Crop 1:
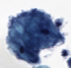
Papanicolaou-stained cervical cytology.
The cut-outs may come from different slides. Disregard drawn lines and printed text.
Shift in flora suggestive of bacterial vaginosis. Category: organism.
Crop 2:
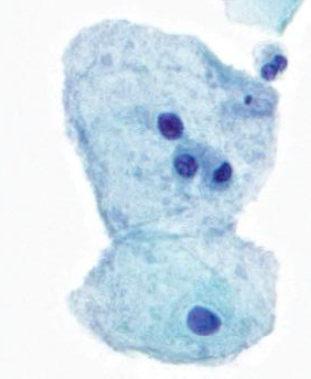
Read as intermediate squamous cell(s).
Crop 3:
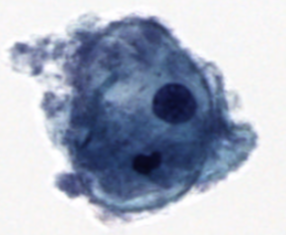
Seen here: shift in flora suggestive of bacterial vaginosis (category: organism).
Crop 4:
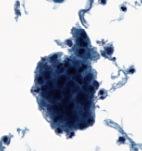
Read as parabasal cell(s).
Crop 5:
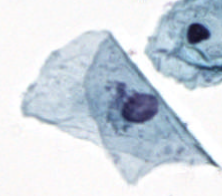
This shows intermediate squamous cell(s).